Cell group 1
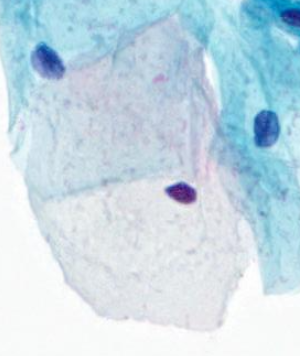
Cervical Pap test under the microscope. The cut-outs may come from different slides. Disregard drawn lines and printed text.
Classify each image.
The finding here is superficial squamous cell(s).
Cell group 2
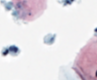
Trichomonas vaginalis.
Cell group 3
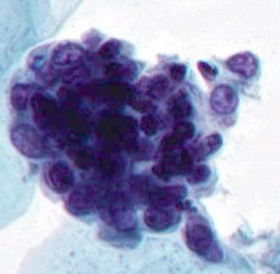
Interpretation: endometrial cells.